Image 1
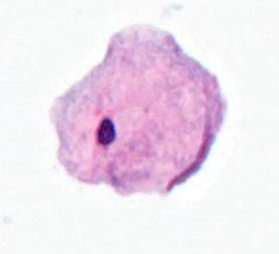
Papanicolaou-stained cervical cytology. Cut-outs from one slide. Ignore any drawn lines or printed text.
Superficial squamous cell(s). Category: normal cellular component.
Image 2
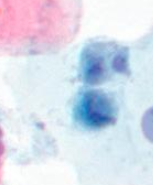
Seen here: Trichomonas vaginalis (category: organism).
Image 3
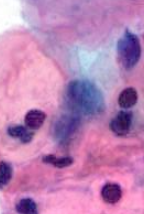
The finding here is Trichomonas vaginalis.
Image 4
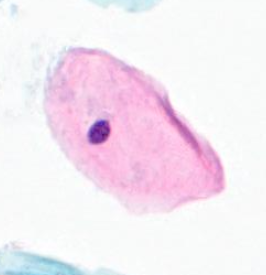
Interpretation: superficial squamous cell(s).